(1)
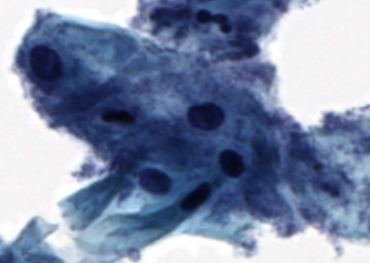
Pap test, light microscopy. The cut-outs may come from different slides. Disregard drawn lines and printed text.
Read as Gardnerella vaginalis.
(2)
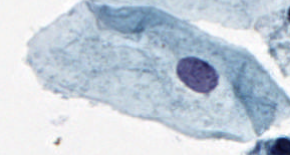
This shows intermediate squamous cell(s).
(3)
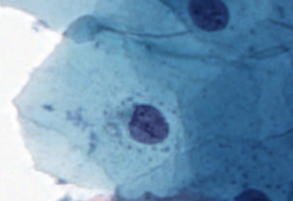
Seen here: intermediate squamous cell(s) (category: normal cellular component).
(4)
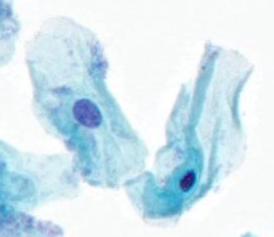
Interpretation: intermediate squamous cell(s).
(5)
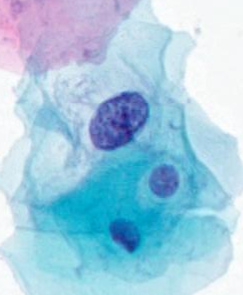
ASC-US.
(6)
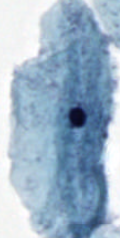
Read as superficial squamous cell(s).
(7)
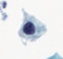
Read as LSIL.
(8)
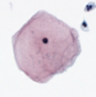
The finding here is superficial squamous cell(s).